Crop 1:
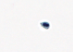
Pap test, light microscopy.
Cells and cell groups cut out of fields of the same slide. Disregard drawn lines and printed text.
The finding here is neutrophil(s).
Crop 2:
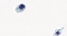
The finding here is neutrophil(s).
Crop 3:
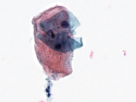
Interpretation: keratotic change.
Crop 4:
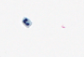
The finding here is neutrophil(s).
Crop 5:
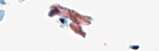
Seen here: keratotic change (category: non-neoplastic finding).